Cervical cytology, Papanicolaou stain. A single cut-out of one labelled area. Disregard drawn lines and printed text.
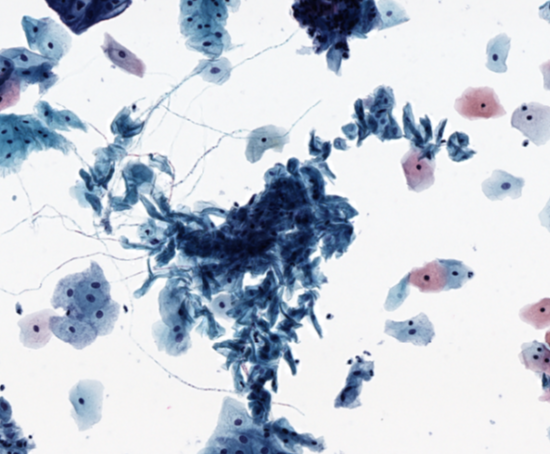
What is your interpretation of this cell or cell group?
Fungal organisms morphologically consistent with Candida spp. Category: organism.